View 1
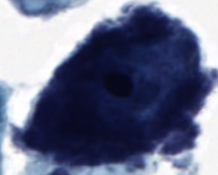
Papanicolaou-stained cervical cytology.
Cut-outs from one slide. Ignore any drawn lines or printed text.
Seen here: Gardnerella vaginalis (shift in flora suggestive of bacterial vaginosis) (category: organism).
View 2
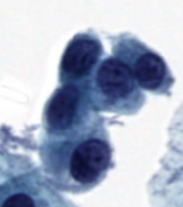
Endocervical glandular cell(s).
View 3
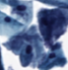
Gardnerella vaginalis (shift in flora suggestive of bacterial vaginosis). Category: organism.
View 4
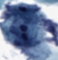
This shows Gardnerella vaginalis (shift in flora suggestive of bacterial vaginosis).
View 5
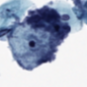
Read as Gardnerella vaginalis (shift in flora suggestive of bacterial vaginosis).
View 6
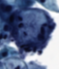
Read as Gardnerella vaginalis (shift in flora suggestive of bacterial vaginosis).